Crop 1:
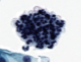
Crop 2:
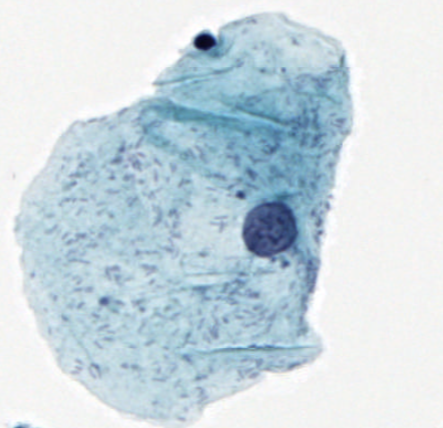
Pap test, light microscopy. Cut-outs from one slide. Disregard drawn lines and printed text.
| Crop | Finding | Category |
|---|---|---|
| 1 | polymorphonuclear neutrophil(s) | - |
| 2 | intermediate squamous cell(s) | normal cellular component |